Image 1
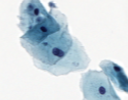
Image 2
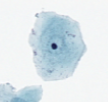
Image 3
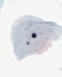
Gynecologic cytology (Pap test).
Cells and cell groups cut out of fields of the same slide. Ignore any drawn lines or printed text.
Image 1: intermediate squamous cell(s)
Image 2: superficial squamous cell(s)
Image 3: superficial squamous cell(s)